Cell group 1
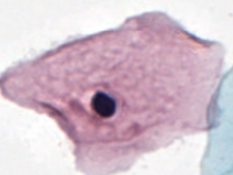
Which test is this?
Papanicolaou-stained cervical cytology.
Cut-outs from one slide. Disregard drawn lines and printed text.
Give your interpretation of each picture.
Read as superficial squamous cell(s).
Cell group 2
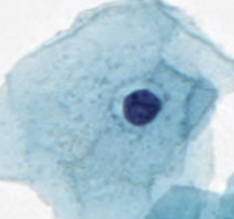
This shows intermediate squamous cell(s).
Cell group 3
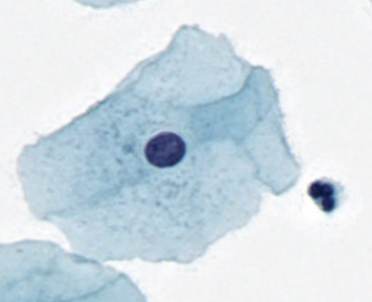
This shows intermediate squamous cell(s).
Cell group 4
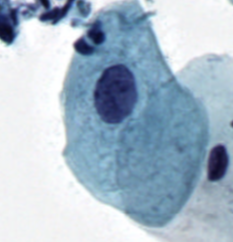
Intermediate squamous cell(s). Category: normal cellular component.